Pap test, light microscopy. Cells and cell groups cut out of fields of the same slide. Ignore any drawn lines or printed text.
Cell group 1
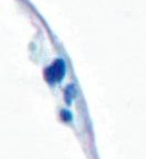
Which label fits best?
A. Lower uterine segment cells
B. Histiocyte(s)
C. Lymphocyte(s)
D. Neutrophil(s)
D. Neutrophil(s)
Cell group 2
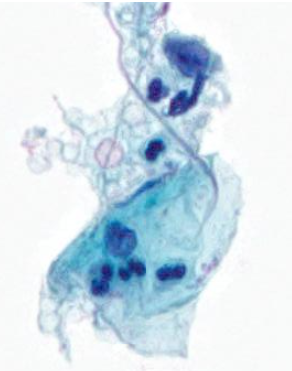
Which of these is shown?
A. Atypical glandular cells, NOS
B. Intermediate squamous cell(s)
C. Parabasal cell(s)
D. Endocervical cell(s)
B. Intermediate squamous cell(s)
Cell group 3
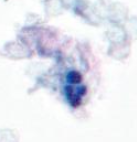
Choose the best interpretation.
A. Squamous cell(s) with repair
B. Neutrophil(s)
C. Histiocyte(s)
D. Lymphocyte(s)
B. Neutrophil(s)